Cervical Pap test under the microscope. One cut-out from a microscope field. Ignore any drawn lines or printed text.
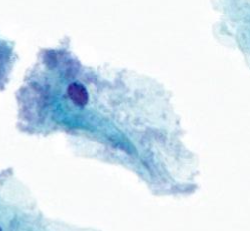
The finding here is shift in flora suggestive of bacterial vaginosis.